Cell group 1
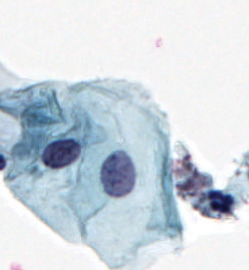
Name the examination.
Cervical Pap test under the microscope.
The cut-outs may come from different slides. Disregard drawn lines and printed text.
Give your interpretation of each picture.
This shows intermediate squamous cell(s).
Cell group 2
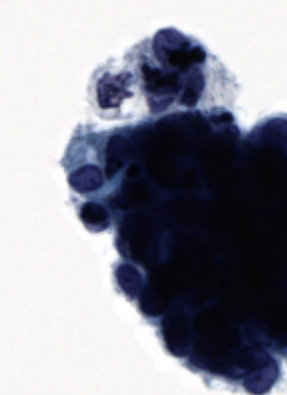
ASC-H. Category: epithelial cell abnormality, squamous.
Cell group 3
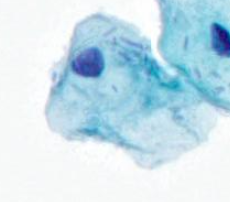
Interpretation: intermediate squamous cell(s).
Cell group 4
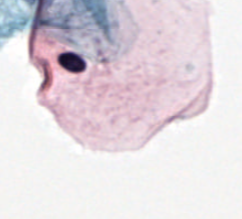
This shows superficial squamous cell(s).